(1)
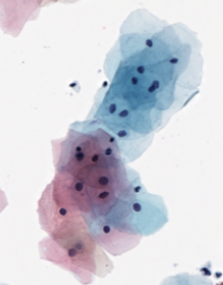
Cervical Pap test under the microscope.
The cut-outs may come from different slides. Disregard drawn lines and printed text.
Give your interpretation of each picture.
Read as intermediate squamous cell(s).
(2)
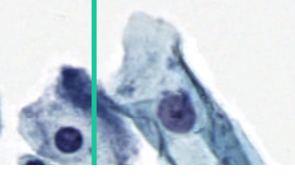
The finding here is intermediate squamous cell(s).
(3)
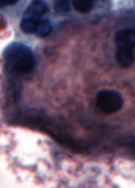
Seen here: Gardnerella vaginalis (shift in flora suggestive of bacterial vaginosis) (category: organism).
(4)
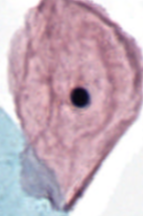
The finding here is superficial squamous cell(s).
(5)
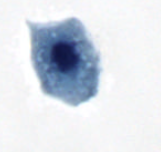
Interpretation: parabasal cell(s).
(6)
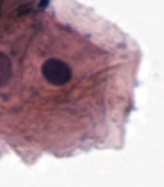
This shows superficial squamous cell(s).
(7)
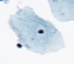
Intermediate squamous cell(s). Category: normal cellular component.
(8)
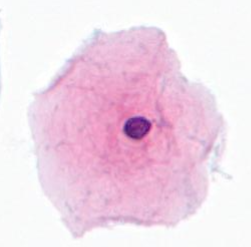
Superficial squamous cell(s). Category: normal cellular component.